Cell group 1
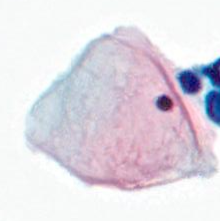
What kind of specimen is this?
Cervical Pap test under the microscope.
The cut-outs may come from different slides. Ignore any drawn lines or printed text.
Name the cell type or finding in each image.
This shows superficial squamous cell(s).
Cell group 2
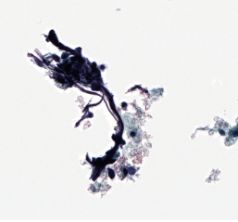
High-grade squamous intraepithelial lesion (HSIL).
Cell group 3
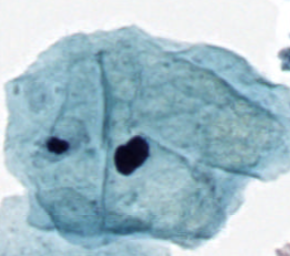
Intermediate squamous cell(s).
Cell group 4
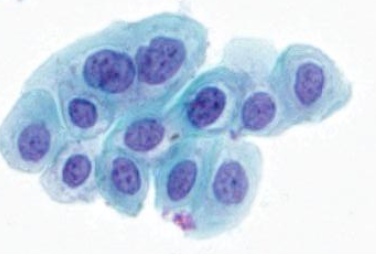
Interpretation: squamous metaplasia.